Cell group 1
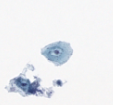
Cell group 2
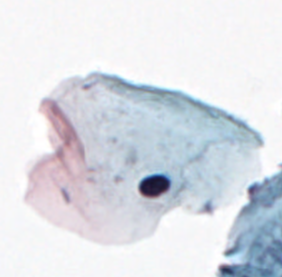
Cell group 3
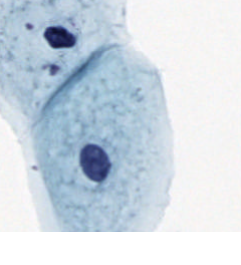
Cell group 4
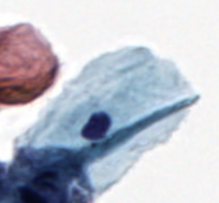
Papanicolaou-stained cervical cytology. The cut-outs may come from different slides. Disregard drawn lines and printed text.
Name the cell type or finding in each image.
Cell group 1: squamous cell(s) with a perinuclear halo
Cell group 2: superficial squamous cell(s)
Cell group 3: intermediate squamous cell(s)
Cell group 4: intermediate squamous cell(s)